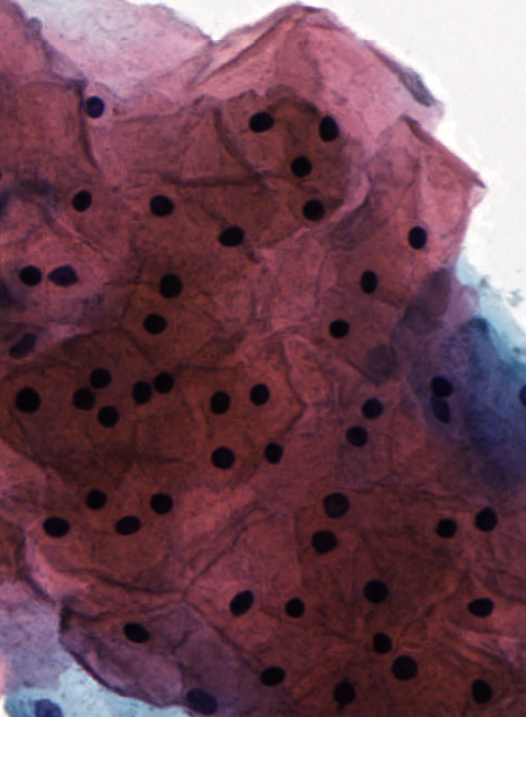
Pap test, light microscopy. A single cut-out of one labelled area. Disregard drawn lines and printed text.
Finding: superficial squamous cell(s)
Category: normal cellular component